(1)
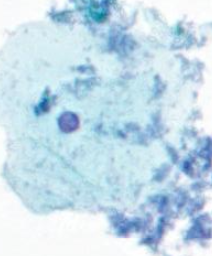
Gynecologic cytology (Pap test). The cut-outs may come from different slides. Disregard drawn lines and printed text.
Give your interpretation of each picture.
Shift in flora suggestive of bacterial vaginosis.
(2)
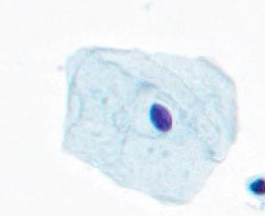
Read as intermediate squamous cell(s).
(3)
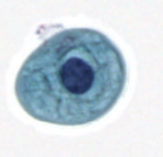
The finding here is parabasal cell(s).
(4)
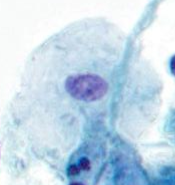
Intermediate squamous cell(s). Category: normal cellular component.
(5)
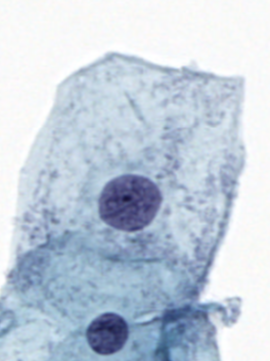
Shift in flora suggestive of bacterial vaginosis. Category: organism.